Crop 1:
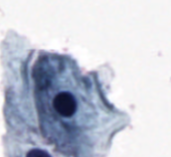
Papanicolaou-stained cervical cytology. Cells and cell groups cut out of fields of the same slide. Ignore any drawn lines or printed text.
{"finding": "superficial squamous cell(s)", "category": "normal cellular component"}
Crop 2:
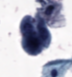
{"finding": "squamous metaplasia", "category": "non-neoplastic finding"}
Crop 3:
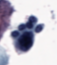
{"finding": "HSV-infected cell(s)", "category": "organism"}